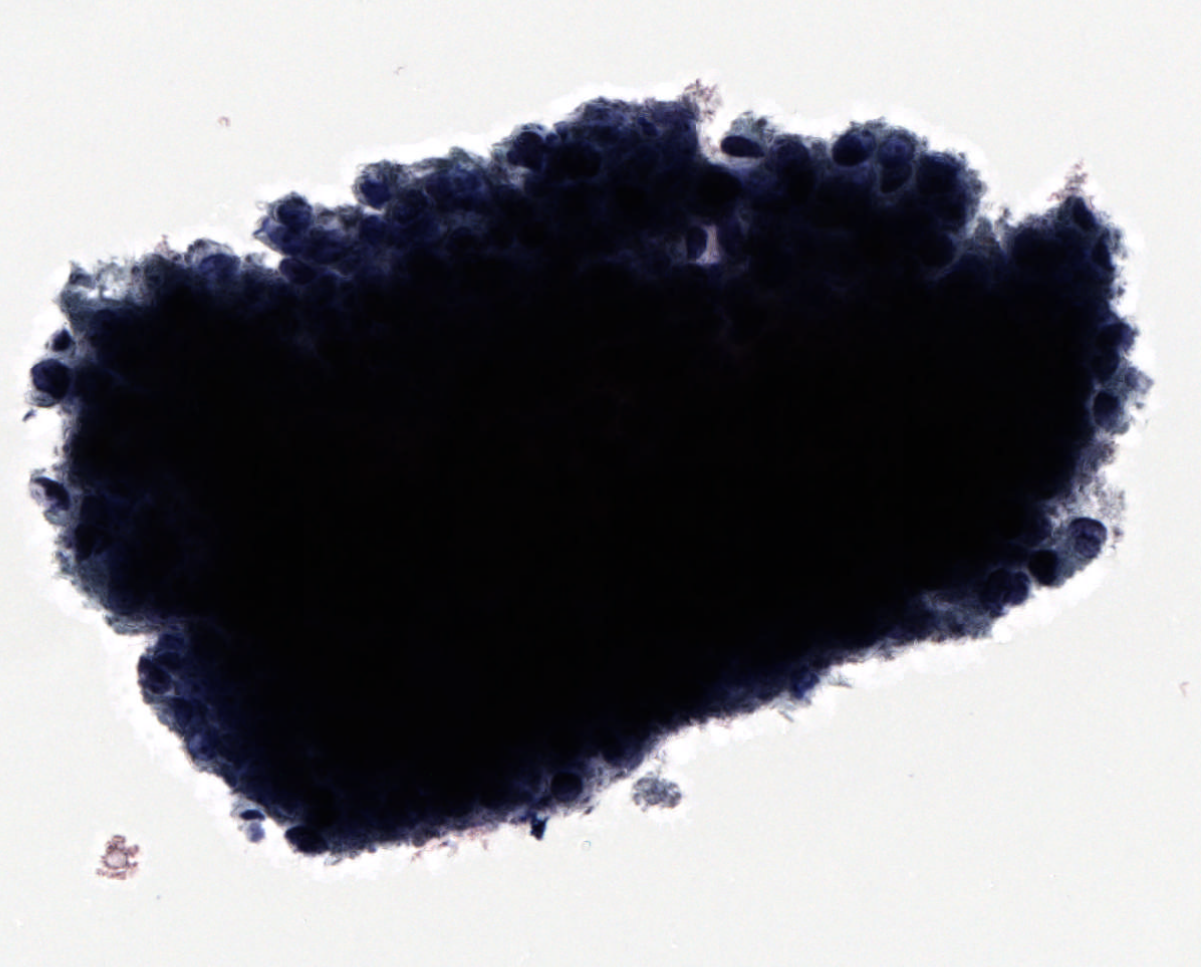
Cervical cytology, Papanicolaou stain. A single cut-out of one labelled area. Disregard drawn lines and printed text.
The finding here is high-grade squamous intraepithelial lesion (HSIL).